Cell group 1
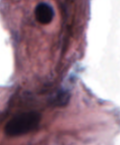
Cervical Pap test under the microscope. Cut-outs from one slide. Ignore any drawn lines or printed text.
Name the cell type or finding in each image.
Superficial squamous cell(s).
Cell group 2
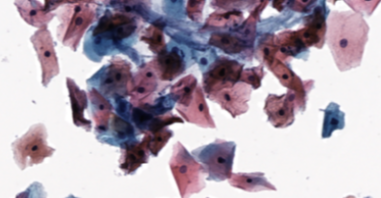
Interpretation: Candida spp.
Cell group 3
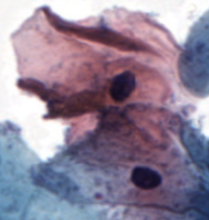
This shows superficial squamous cell(s).
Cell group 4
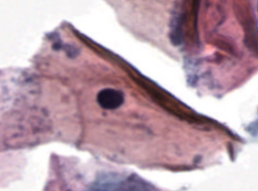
The finding here is superficial squamous cell(s).
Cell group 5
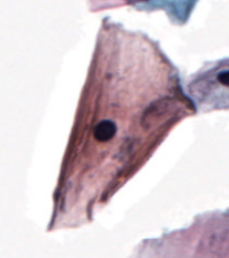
Superficial squamous cell(s).